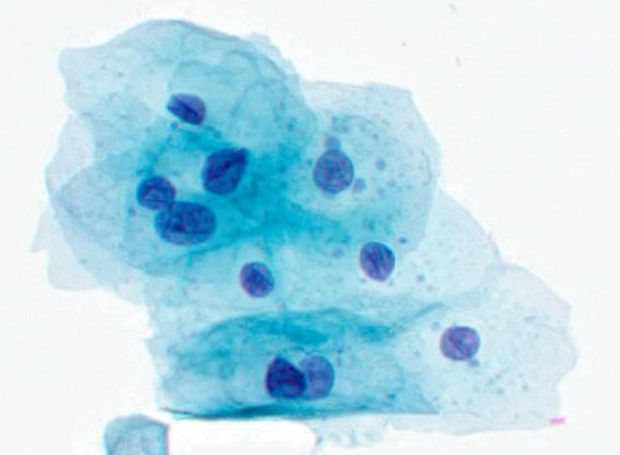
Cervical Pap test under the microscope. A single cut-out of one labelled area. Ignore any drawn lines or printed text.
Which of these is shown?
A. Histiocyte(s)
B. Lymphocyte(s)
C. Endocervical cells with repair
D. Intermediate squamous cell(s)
D. Intermediate squamous cell(s)